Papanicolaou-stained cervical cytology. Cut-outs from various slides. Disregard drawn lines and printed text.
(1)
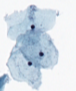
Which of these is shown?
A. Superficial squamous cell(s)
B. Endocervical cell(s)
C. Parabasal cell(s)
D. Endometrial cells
A. Superficial squamous cell(s)
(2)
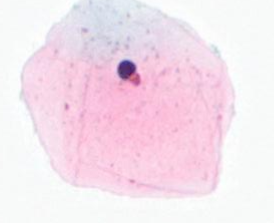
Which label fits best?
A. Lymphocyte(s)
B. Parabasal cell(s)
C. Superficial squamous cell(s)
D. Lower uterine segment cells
C. Superficial squamous cell(s)
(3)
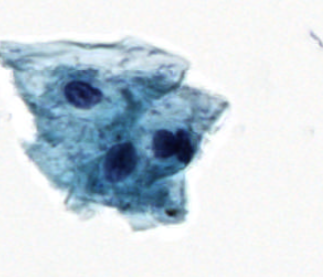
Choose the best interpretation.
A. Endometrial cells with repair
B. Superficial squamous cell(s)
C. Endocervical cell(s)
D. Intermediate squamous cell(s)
D. Intermediate squamous cell(s)